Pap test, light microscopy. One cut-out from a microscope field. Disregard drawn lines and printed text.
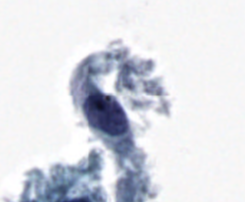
Finding: endocervical cell(s)
Category: normal cellular component